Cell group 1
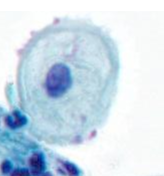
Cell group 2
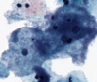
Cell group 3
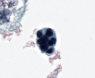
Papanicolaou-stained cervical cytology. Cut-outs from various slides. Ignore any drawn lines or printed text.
Cell group 1: intermediate squamous cell(s)
Cell group 2: Gardnerella vaginalis
Cell group 3: atypical glandular cells, not otherwise specified (AGC-NOS)